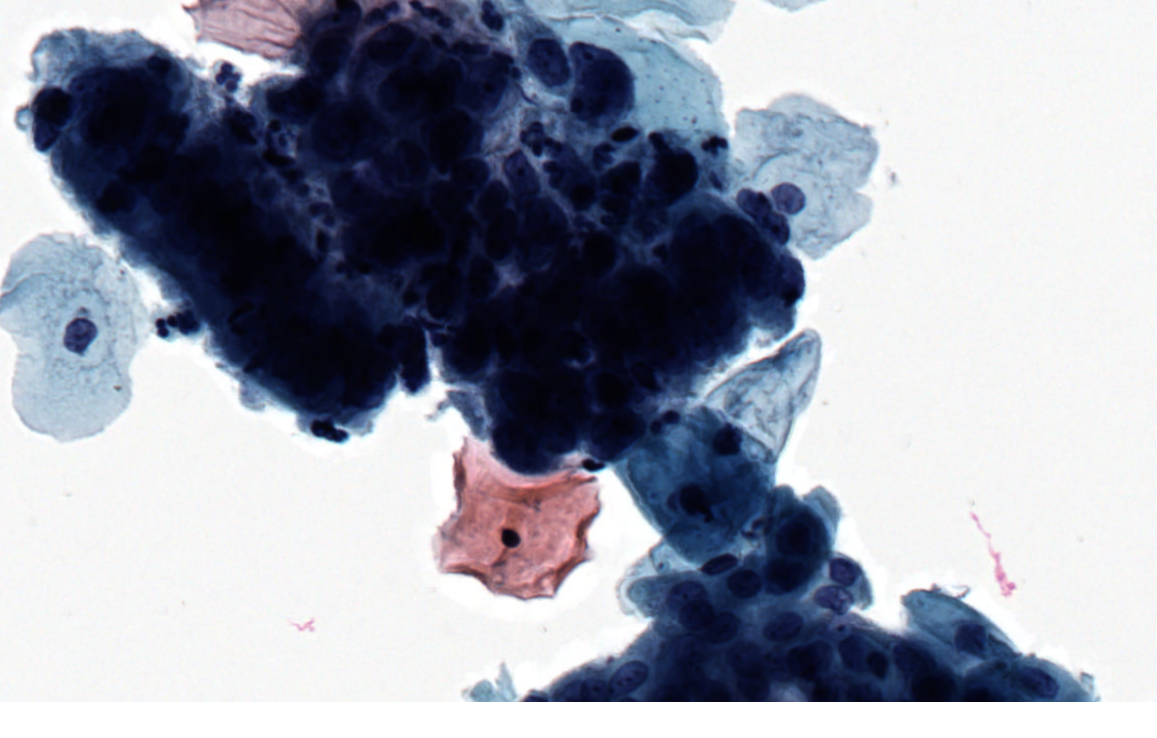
Gynecologic cytology (Pap test).
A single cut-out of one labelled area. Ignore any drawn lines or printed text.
Seen here: adenocarcinoma in situ (AIS) (category: epithelial cell abnormality, glandular).